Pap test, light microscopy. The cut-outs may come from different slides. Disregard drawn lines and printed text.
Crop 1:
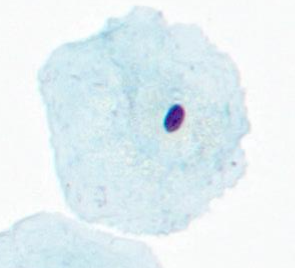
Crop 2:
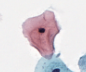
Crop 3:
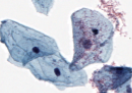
Crop 1: superficial squamous cell(s)
Crop 2: superficial squamous cell(s)
Crop 3: intermediate squamous cell(s)